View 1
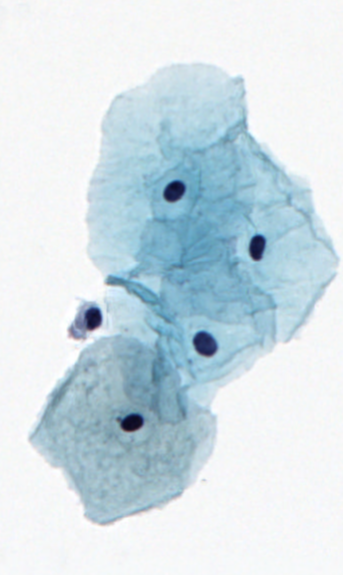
Gynecologic cytology (Pap test).
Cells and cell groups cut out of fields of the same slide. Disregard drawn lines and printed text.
Finding: superficial squamous cell(s)
Category: normal cellular component
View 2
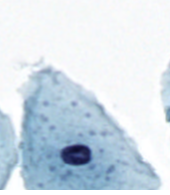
Finding: intermediate squamous cell(s)
Category: normal cellular component
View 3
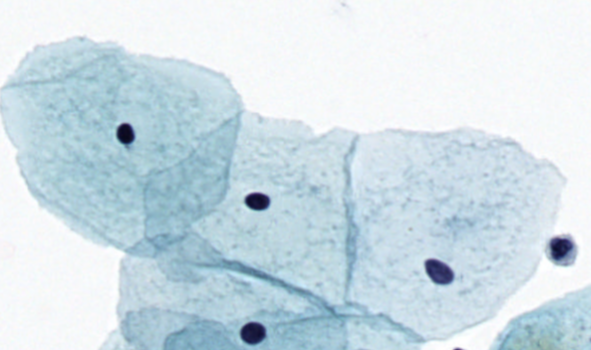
Finding: superficial squamous cell(s)
Category: normal cellular component
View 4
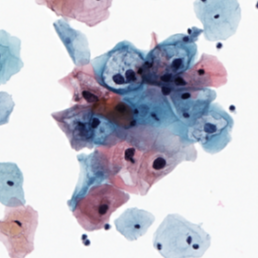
Finding: LSIL
Category: epithelial cell abnormality, squamous
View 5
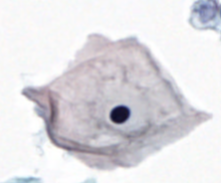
Finding: superficial squamous cell(s)
Category: normal cellular component
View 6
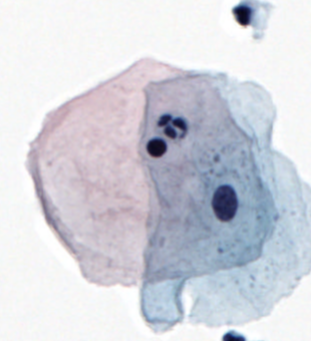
Finding: superficial squamous cell(s)
Category: normal cellular component
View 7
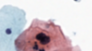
Finding: LSIL
Category: epithelial cell abnormality, squamous
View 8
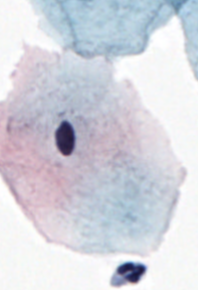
Finding: superficial squamous cell(s)
Category: normal cellular component